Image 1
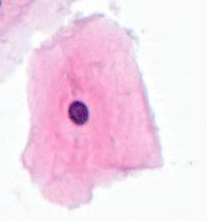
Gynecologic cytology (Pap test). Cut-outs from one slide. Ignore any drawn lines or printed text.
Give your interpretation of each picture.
Seen here: superficial squamous cell(s) (category: normal cellular component).
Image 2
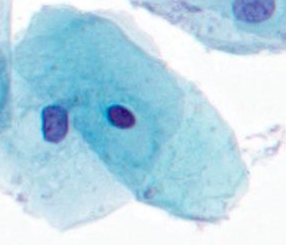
Read as intermediate squamous cell(s).
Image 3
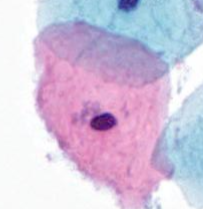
Superficial squamous cell(s).
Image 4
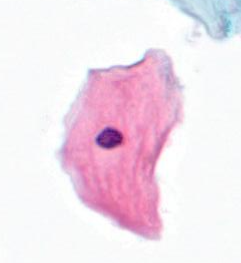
Superficial squamous cell(s).
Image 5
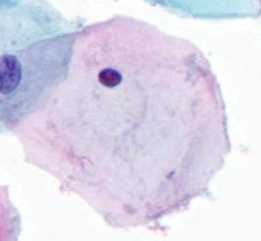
Superficial squamous cell(s). Category: normal cellular component.